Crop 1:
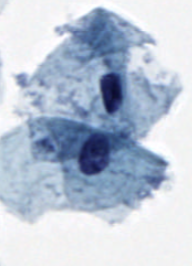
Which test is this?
Cervical cytology, Papanicolaou stain.
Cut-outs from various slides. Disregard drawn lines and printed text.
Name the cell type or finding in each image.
Read as intermediate squamous cell(s).
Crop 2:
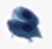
Read as squamous metaplasia.
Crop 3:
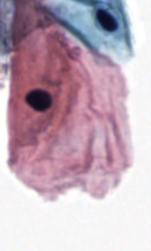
Superficial squamous cell(s).
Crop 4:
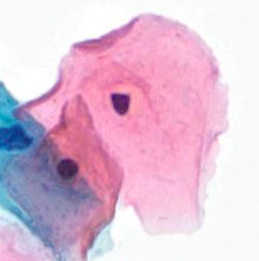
The finding here is superficial squamous cell(s).
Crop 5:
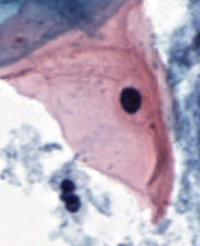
Seen here: superficial squamous cell(s) (category: normal cellular component).